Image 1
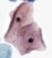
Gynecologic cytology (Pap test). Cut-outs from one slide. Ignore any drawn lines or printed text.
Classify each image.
Interpretation: superficial squamous cell(s).
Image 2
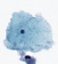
Intermediate squamous cell(s).
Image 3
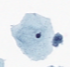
Intermediate squamous cell(s). Category: normal cellular component.
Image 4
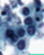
Read as ASC-H.
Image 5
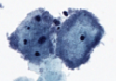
The finding here is Gardnerella vaginalis (shift in flora suggestive of bacterial vaginosis).
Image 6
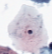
Superficial squamous cell(s). Category: normal cellular component.